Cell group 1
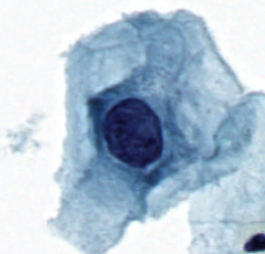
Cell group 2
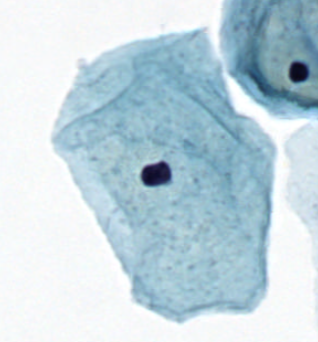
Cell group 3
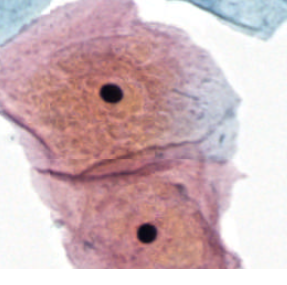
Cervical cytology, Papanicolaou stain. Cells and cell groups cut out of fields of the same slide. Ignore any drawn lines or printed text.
Cell group 1: low-grade squamous intraepithelial lesion (LSIL)
Cell group 2: superficial squamous cell(s)
Cell group 3: superficial squamous cell(s)